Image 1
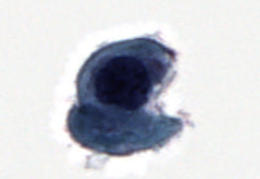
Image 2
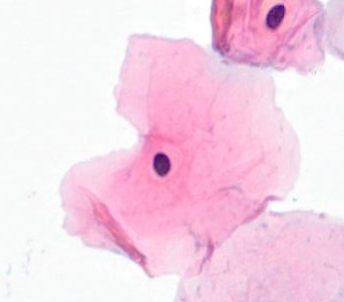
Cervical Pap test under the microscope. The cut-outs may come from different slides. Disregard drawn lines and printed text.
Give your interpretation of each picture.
Image 1: ASC-H
Image 2: superficial squamous cell(s)